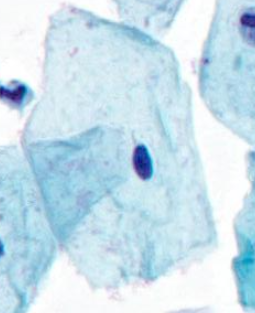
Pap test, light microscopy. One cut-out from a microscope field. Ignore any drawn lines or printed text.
{"finding": "superficial squamous cell(s)", "category": "normal cellular component"}